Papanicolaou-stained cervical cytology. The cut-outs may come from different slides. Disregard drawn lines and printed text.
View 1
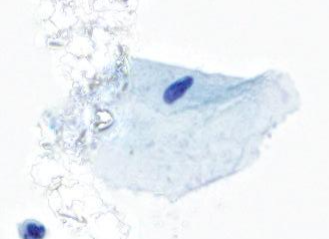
Finding: superficial squamous cell(s)
Category: normal cellular component
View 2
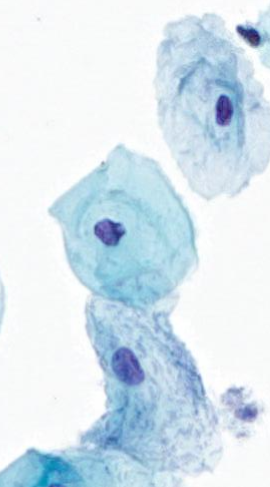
Finding: intermediate squamous cell(s)
Category: normal cellular component
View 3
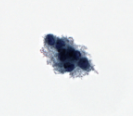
Finding: ASC-H
Category: epithelial cell abnormality, squamous
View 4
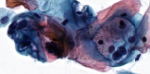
Finding: LSIL
Category: epithelial cell abnormality, squamous
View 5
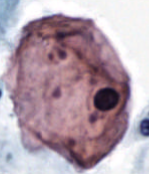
Finding: superficial squamous cell(s)
Category: normal cellular component
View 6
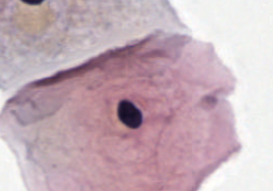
Finding: superficial squamous cell(s)
Category: normal cellular component